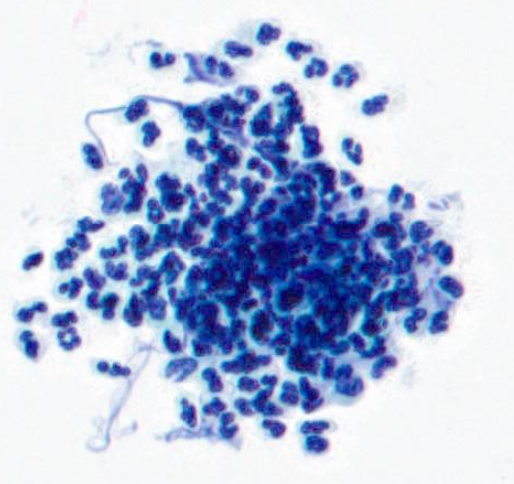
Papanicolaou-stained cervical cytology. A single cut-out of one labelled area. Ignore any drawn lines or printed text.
Read as neutrophil(s).